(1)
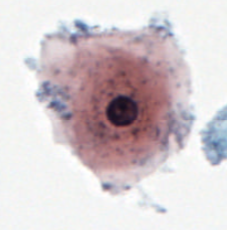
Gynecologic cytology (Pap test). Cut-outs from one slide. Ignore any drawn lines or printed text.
Finding: Gardnerella vaginalis
Category: organism
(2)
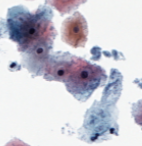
Finding: Gardnerella vaginalis
Category: organism
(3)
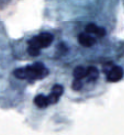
Finding: polymorphonuclear neutrophil(s)
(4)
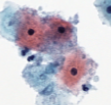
Finding: Gardnerella vaginalis
Category: organism
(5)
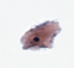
Finding: Gardnerella vaginalis
Category: organism
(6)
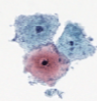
Finding: Gardnerella vaginalis
Category: organism
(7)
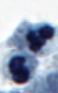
Finding: polymorphonuclear neutrophil(s)
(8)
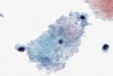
Finding: Gardnerella vaginalis
Category: organism